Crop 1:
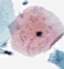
Papanicolaou-stained cervical cytology.
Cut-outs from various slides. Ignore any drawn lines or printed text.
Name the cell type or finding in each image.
Superficial squamous cell(s).
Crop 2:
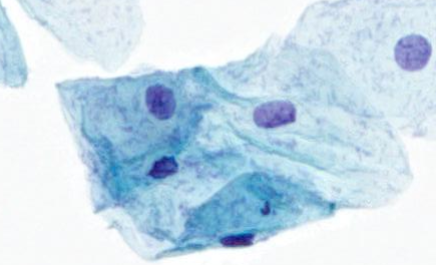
Atypical squamous cells of undetermined significance (ASC-US).
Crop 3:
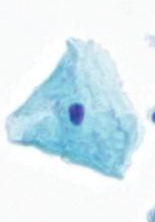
Seen here: intermediate squamous cell(s) (category: normal cellular component).
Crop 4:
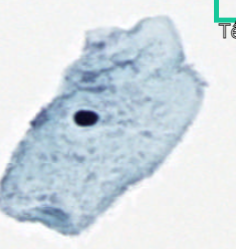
The finding here is superficial squamous cell(s).
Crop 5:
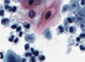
The finding here is Trichomonas vaginalis.